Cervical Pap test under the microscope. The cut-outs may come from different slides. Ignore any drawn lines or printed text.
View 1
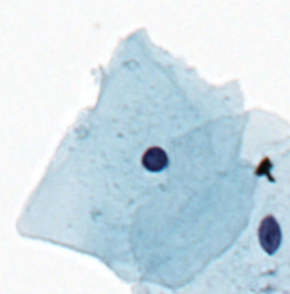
Finding: superficial squamous cell(s)
Category: normal cellular component
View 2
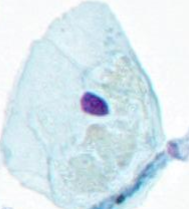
Finding: superficial squamous cell(s)
Category: normal cellular component
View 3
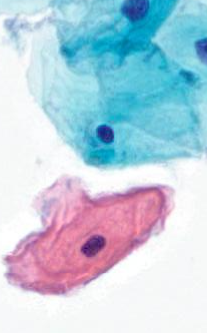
Finding: superficial squamous cell(s)
Category: normal cellular component
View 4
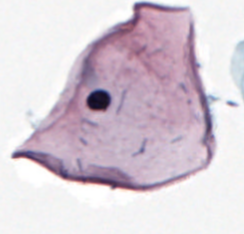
Finding: superficial squamous cell(s)
Category: normal cellular component